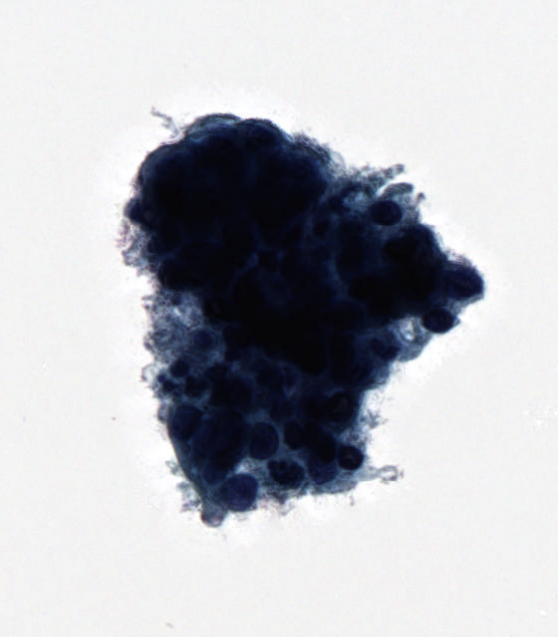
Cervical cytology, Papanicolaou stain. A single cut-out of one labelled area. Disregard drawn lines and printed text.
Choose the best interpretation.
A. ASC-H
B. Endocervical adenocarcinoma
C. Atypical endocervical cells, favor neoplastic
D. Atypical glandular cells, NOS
D. Atypical glandular cells, NOS